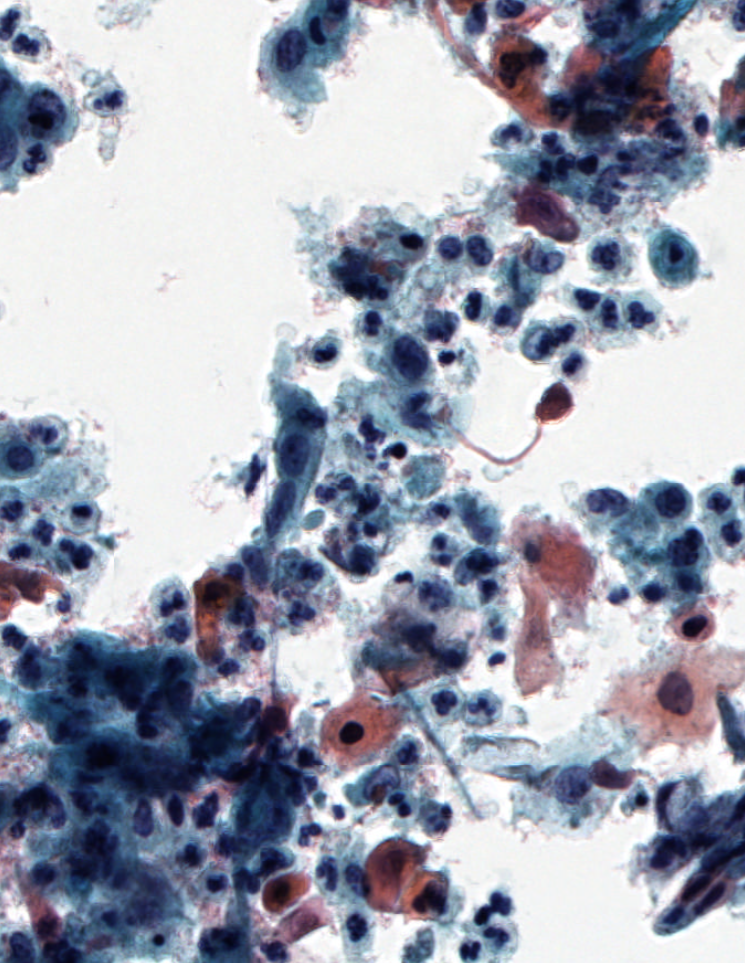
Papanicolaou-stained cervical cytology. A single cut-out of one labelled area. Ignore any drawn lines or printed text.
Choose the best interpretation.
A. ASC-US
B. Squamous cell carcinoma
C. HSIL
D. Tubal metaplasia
B. Squamous cell carcinoma